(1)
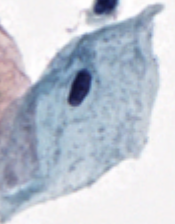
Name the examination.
Papanicolaou-stained cervical cytology.
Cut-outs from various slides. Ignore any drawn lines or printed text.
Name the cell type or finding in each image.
Read as intermediate squamous cell(s).
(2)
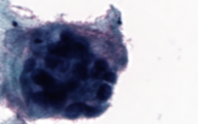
Interpretation: adenocarcinoma, NOS.
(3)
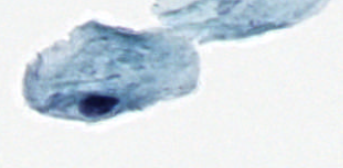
Interpretation: intermediate squamous cell(s).
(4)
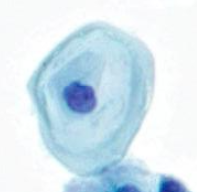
This shows intermediate squamous cell(s).
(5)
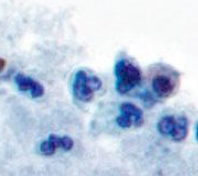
Interpretation: polymorphonuclear neutrophil(s).